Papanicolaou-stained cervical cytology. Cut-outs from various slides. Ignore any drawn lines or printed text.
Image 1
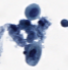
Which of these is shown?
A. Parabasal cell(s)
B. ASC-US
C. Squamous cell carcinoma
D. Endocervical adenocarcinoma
A. Parabasal cell(s)
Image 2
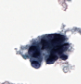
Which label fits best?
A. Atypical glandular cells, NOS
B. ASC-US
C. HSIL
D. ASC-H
C. HSIL
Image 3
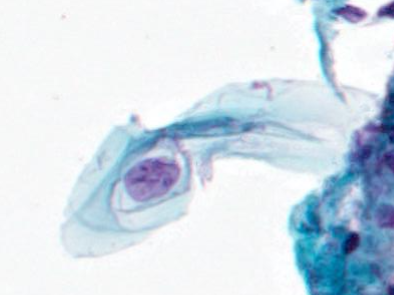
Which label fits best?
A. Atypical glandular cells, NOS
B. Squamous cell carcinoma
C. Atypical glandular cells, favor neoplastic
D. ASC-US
D. ASC-US